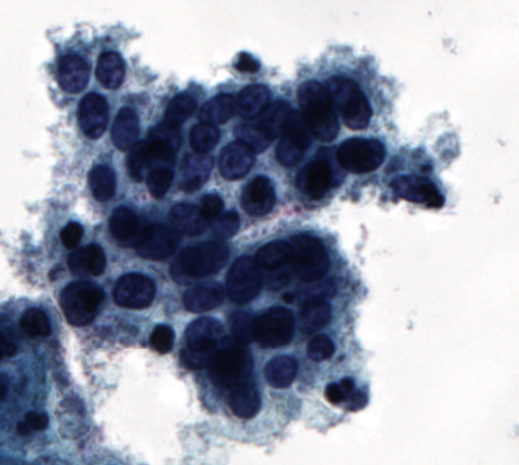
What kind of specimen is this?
Cervical Pap test under the microscope.
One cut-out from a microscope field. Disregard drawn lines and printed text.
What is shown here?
Read as adenocarcinoma in situ.